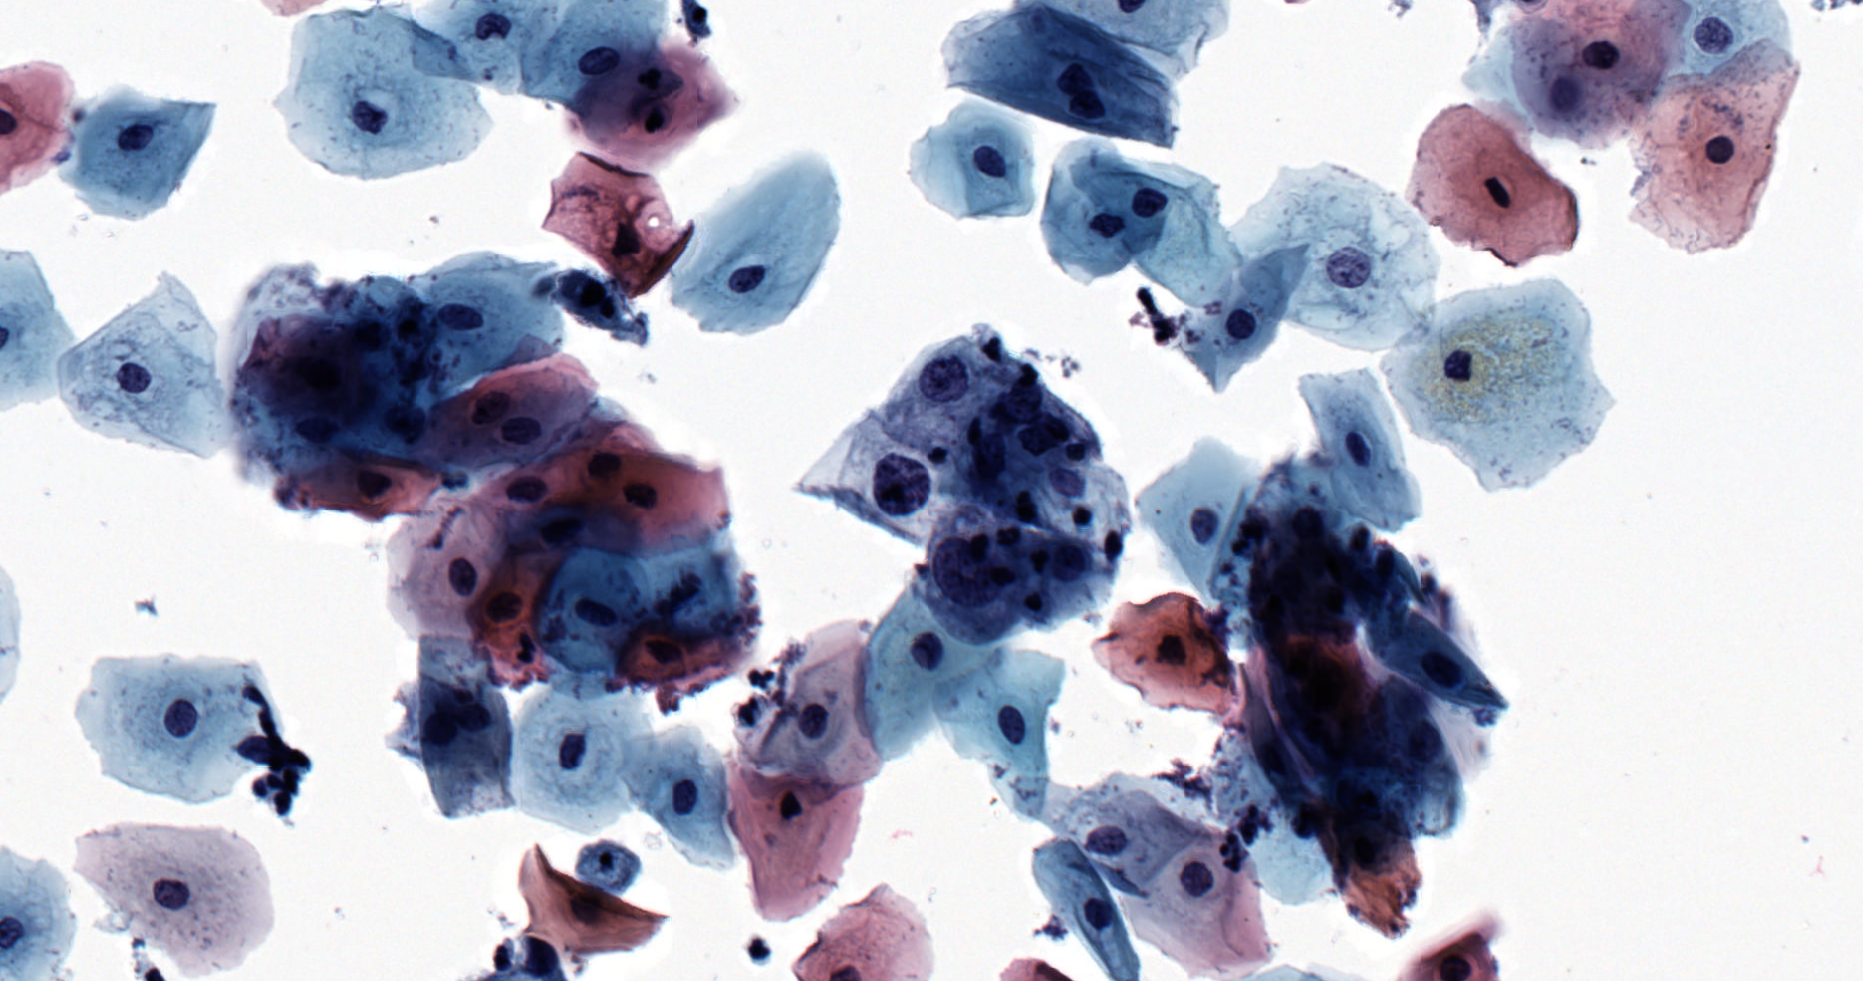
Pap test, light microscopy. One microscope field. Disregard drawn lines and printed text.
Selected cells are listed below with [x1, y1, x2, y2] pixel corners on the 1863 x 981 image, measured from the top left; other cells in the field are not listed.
- [1364, 245, 1646, 511]: superficial squamous cell(s)
- [1390, 91, 1602, 277]: superficial squamous cell(s)
- [1620, 12, 1819, 263]: superficial squamous cell(s)